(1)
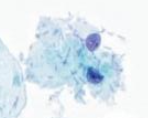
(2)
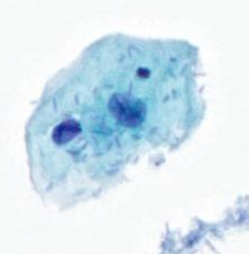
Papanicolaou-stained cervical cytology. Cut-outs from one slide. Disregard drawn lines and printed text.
Image 1: intermediate squamous cell(s)
Image 2: intermediate squamous cell(s)